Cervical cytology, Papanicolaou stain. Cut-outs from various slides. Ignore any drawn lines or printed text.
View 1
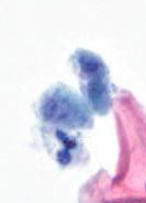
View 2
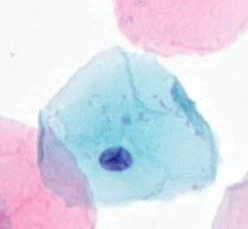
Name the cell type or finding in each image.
View 1: Trichomonas vaginalis
View 2: intermediate squamous cell(s)